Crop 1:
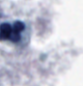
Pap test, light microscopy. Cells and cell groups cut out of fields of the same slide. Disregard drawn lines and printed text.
Finding: polymorphonuclear neutrophil(s)
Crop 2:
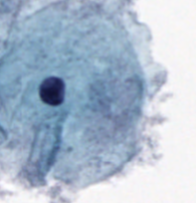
Finding: superficial squamous cell(s)
Category: normal cellular component
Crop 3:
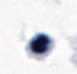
Finding: polymorphonuclear neutrophil(s)
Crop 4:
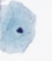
Finding: superficial squamous cell(s)
Category: normal cellular component
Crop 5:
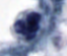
Finding: polymorphonuclear neutrophil(s)
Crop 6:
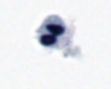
Finding: polymorphonuclear neutrophil(s)
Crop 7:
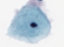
Finding: superficial squamous cell(s)
Category: normal cellular component
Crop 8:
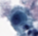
Finding: parabasal cell(s)
Category: normal cellular component